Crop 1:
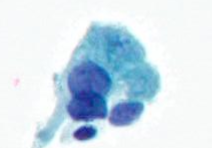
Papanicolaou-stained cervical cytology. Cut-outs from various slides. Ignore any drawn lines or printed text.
Seen here: atypical endocervical cells, favor neoplastic (category: epithelial cell abnormality, glandular).
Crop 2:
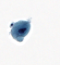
Seen here: squamous metaplasia (category: non-neoplastic finding).
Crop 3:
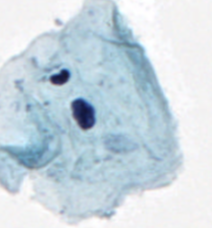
Interpretation: superficial squamous cell(s).
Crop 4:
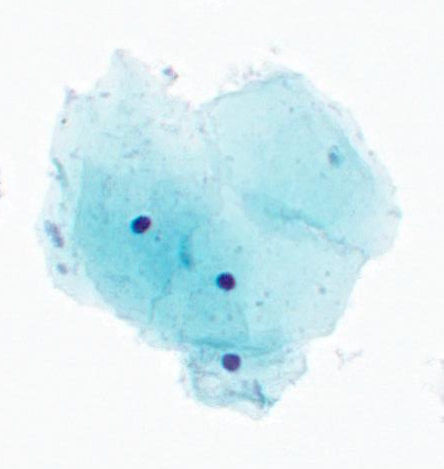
Interpretation: superficial squamous cell(s).